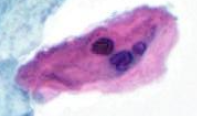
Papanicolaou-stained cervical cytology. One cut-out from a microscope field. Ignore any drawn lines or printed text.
This shows superficial squamous cell(s).